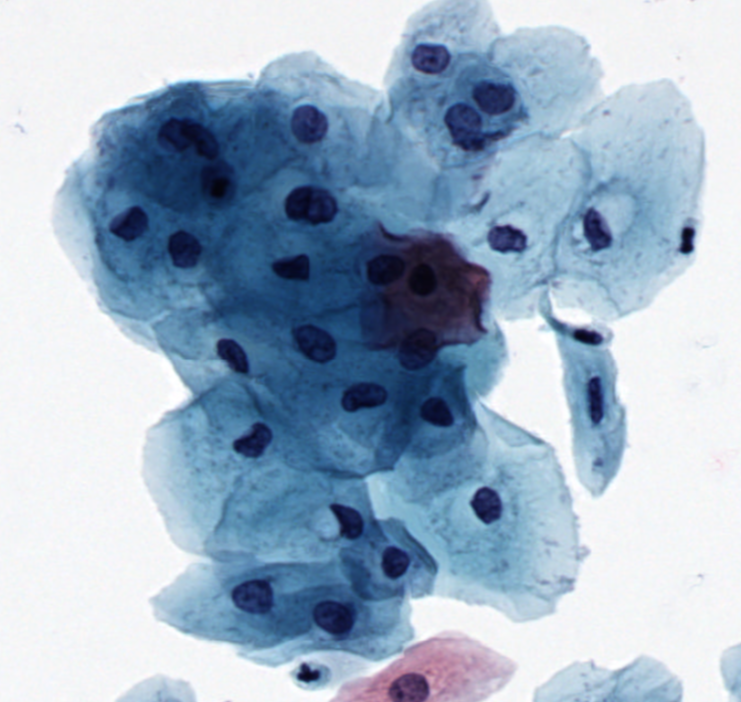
Papanicolaou-stained cervical cytology.
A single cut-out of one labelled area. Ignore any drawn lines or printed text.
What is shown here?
Intermediate squamous cell(s).